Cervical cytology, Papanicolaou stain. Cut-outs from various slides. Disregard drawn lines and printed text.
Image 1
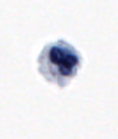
The finding here is neutrophil(s).
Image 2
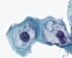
LSIL.
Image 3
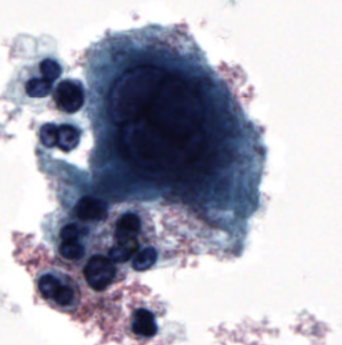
This shows cellular changes consistent with herpes simplex virus.
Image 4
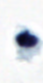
Read as neutrophil(s).
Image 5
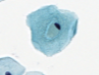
This shows superficial squamous cell(s).